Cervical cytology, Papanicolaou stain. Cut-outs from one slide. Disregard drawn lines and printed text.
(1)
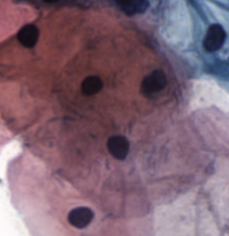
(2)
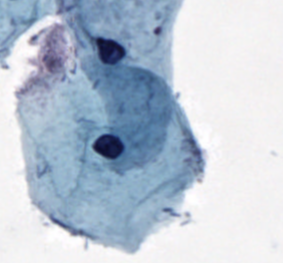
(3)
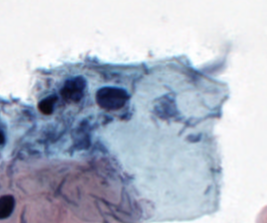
Image 1: superficial squamous cell(s)
Image 2: intermediate squamous cell(s)
Image 3: intermediate squamous cell(s)